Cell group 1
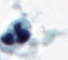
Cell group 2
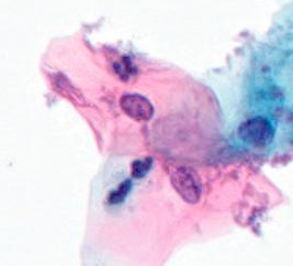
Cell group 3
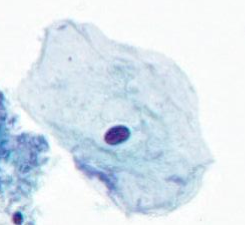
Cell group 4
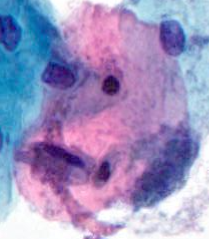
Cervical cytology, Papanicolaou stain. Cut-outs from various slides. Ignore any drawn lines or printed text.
Cell group 1: neutrophil(s)
Cell group 2: keratotic change
Cell group 3: superficial squamous cell(s)
Cell group 4: ASC-US